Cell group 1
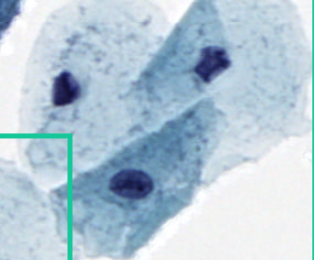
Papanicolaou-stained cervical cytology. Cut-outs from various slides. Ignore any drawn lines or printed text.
The finding here is superficial squamous cell(s).
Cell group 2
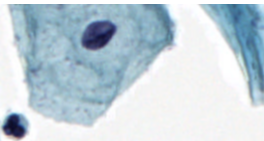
The finding here is intermediate squamous cell(s).
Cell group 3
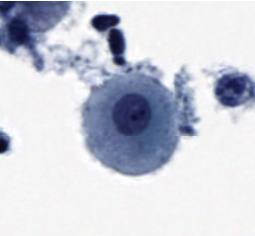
Parabasal cell(s). Category: normal cellular component.